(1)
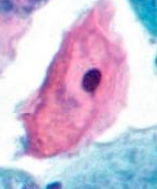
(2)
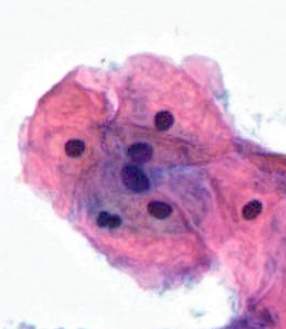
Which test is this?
Cervical Pap test under the microscope.
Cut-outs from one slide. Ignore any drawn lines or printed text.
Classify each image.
Image 1: superficial squamous cell(s)
Image 2: superficial squamous cell(s)